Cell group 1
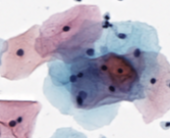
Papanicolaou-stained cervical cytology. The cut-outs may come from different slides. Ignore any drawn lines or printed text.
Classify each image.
Interpretation: superficial squamous cell(s).
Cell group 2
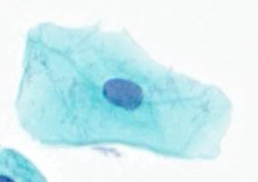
This shows intermediate squamous cell(s).
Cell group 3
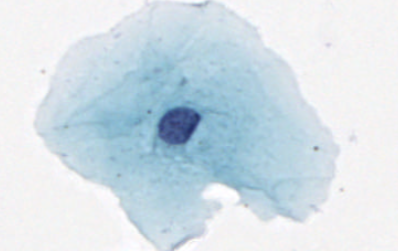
The finding here is intermediate squamous cell(s).
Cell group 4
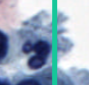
The finding here is polymorphonuclear neutrophil(s).
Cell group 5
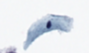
Read as superficial squamous cell(s).